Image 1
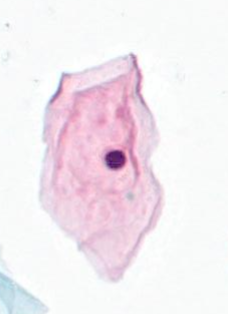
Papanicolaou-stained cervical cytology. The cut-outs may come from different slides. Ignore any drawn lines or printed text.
Superficial squamous cell(s). Category: normal cellular component.
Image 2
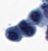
The finding here is ASC-H.
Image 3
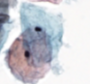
Interpretation: superficial squamous cell(s).
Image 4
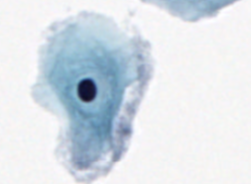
Interpretation: superficial squamous cell(s).
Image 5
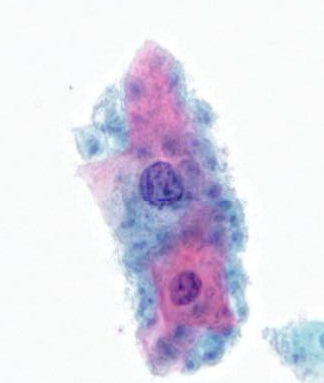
This shows Trichomonas vaginalis.
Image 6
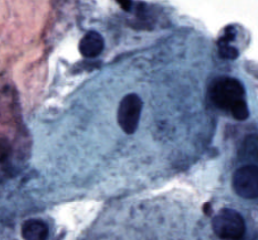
Read as intermediate squamous cell(s).